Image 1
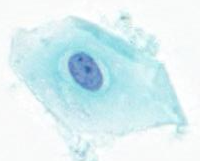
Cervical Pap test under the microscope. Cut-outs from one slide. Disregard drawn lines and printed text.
Seen here: intermediate squamous cell(s) (category: normal cellular component).
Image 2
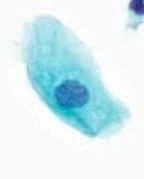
The finding here is intermediate squamous cell(s).
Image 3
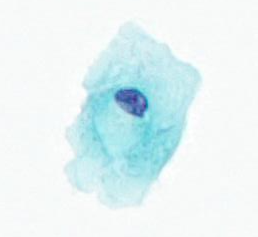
Seen here: intermediate squamous cell(s) (category: normal cellular component).
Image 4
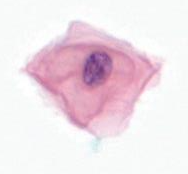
Interpretation: keratotic change.
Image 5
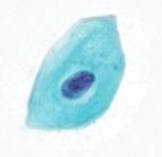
Interpretation: intermediate squamous cell(s).